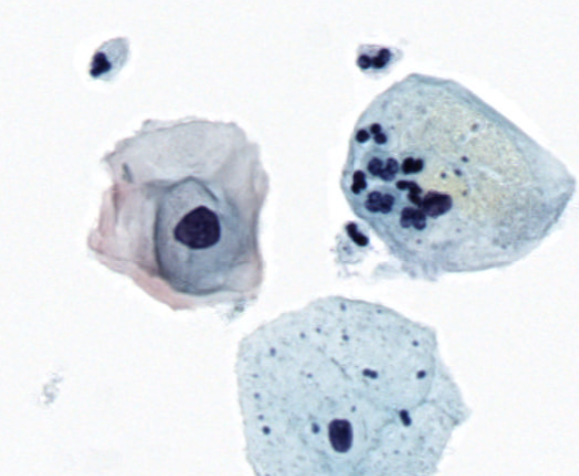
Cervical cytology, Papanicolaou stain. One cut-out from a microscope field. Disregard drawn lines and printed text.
This shows LSIL.